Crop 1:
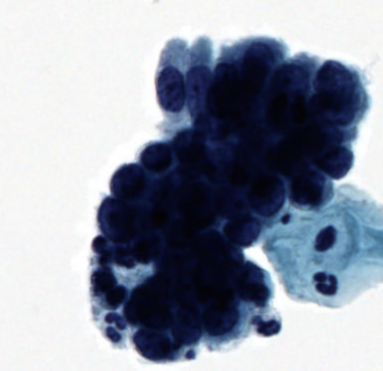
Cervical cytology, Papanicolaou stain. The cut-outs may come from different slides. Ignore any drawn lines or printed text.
The finding here is atypical glandular cells, favor neoplastic.
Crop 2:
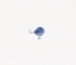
Trichomonas vaginalis. Category: organism.
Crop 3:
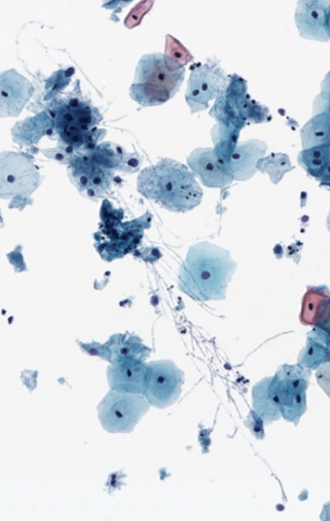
Read as fungal organisms morphologically consistent with Candida spp.
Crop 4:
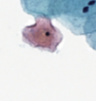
Read as superficial squamous cell(s).
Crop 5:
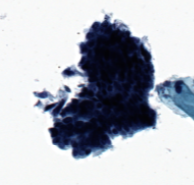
Interpretation: atypical glandular cells, favor neoplastic.